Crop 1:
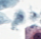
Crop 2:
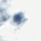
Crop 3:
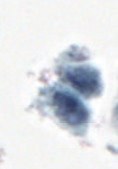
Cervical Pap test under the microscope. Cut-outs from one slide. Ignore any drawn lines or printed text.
Crop 1: Trichomonas vaginalis
Crop 2: Trichomonas vaginalis
Crop 3: Trichomonas vaginalis